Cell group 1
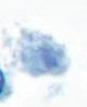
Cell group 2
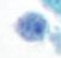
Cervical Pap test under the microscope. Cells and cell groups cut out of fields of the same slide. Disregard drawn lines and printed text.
Cell group 1: Trichomonas vaginalis
Cell group 2: Trichomonas vaginalis